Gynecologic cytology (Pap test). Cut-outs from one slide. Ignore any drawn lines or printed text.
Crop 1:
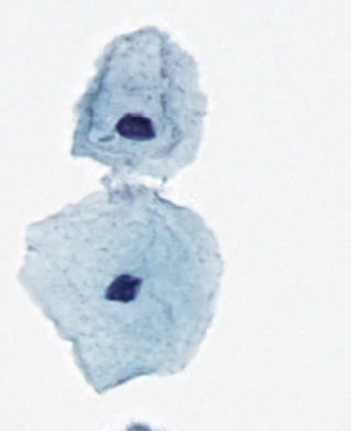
Intermediate squamous cell(s). Category: normal cellular component.
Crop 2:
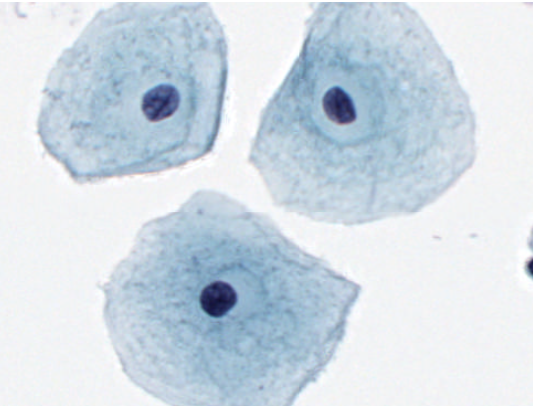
Interpretation: intermediate squamous cell(s).
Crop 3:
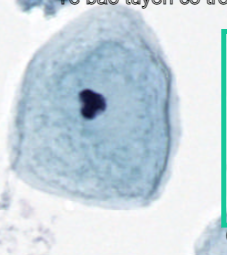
Interpretation: superficial squamous cell(s).
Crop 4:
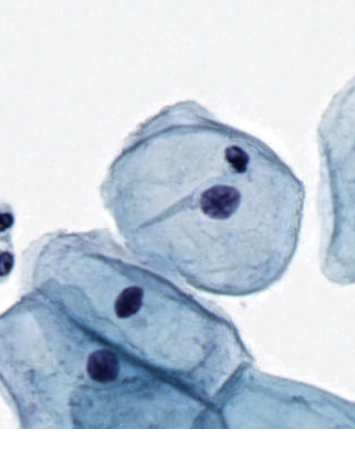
Intermediate squamous cell(s). Category: normal cellular component.
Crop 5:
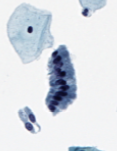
Endocervical glandular cell(s). Category: normal cellular component.
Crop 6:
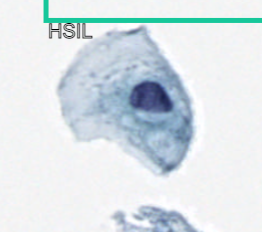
Interpretation: intermediate squamous cell(s).
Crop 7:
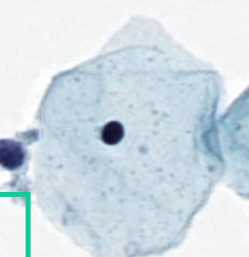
Superficial squamous cell(s).
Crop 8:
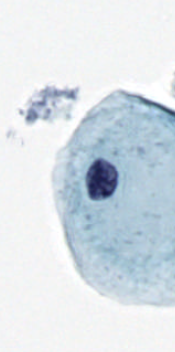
This shows intermediate squamous cell(s).